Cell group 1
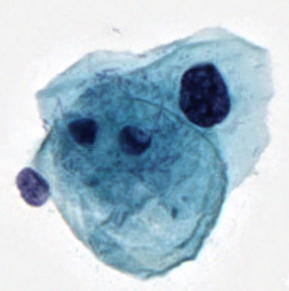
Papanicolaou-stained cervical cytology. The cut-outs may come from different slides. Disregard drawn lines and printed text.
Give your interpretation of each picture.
Seen here: low-grade squamous intraepithelial lesion (LSIL) (category: epithelial cell abnormality, squamous).
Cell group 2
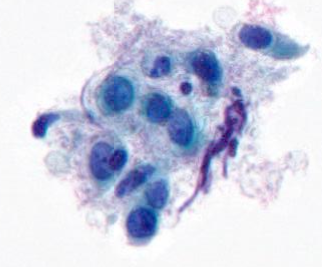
Read as high-grade squamous intraepithelial lesion (HSIL).
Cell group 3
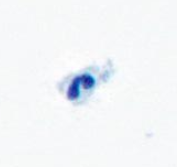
This shows polymorphonuclear neutrophil(s).
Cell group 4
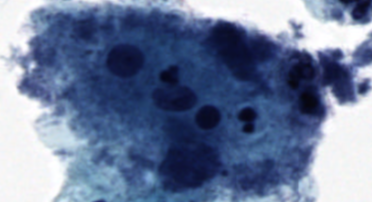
Interpretation: Gardnerella vaginalis.
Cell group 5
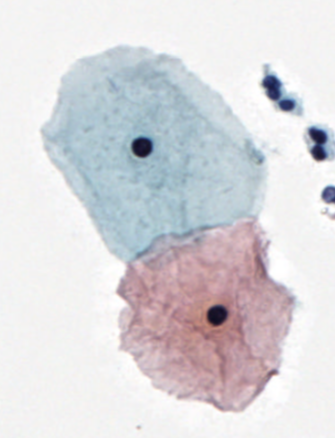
This shows superficial squamous cell(s).